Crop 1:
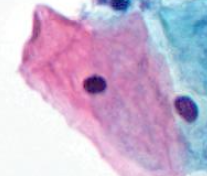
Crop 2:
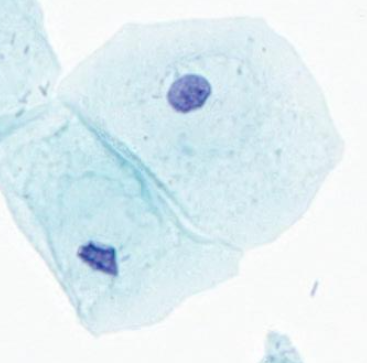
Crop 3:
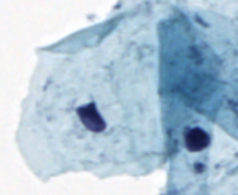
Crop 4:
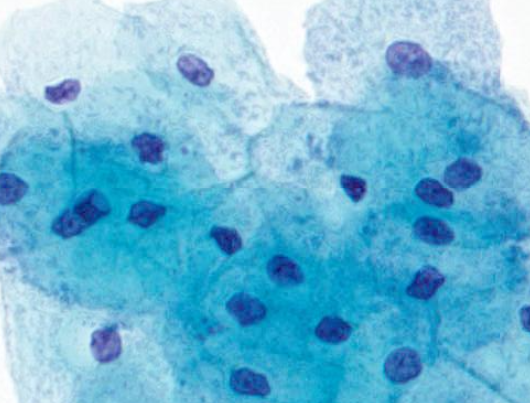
Gynecologic cytology (Pap test).
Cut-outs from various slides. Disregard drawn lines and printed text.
Crop 1: superficial squamous cell(s)
Crop 2: superficial squamous cell(s)
Crop 3: intermediate squamous cell(s)
Crop 4: Gardnerella vaginalis